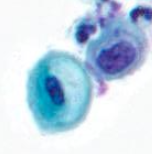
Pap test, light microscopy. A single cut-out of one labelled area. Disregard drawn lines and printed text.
The finding here is atypical squamous cells, cannot exclude HSIL (ASC-H).